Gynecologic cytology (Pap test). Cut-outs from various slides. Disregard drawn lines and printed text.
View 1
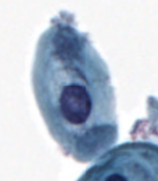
{"finding": "squamous metaplasia", "category": "non-neoplastic finding"}
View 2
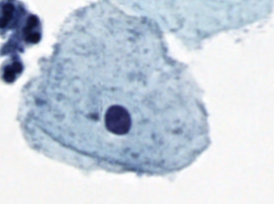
{"finding": "intermediate squamous cell(s)", "category": "normal cellular component"}
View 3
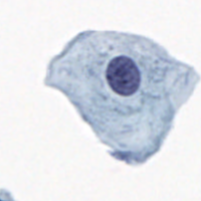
{"finding": "intermediate squamous cell(s)", "category": "normal cellular component"}
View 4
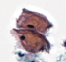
{"finding": "superficial squamous cell(s)", "category": "normal cellular component"}
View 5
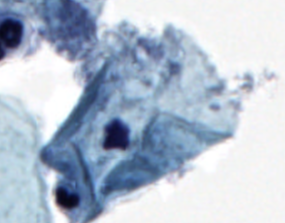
{"finding": "Gardnerella vaginalis", "category": "organism"}
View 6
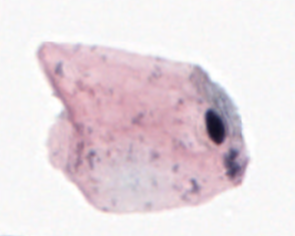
{"finding": "superficial squamous cell(s)", "category": "normal cellular component"}
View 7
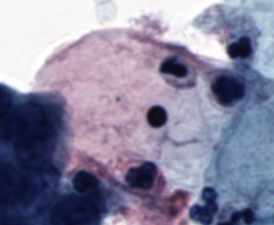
{"finding": "superficial squamous cell(s)", "category": "normal cellular component"}
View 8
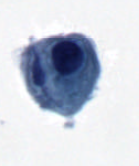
{"finding": "parabasal cell(s)", "category": "normal cellular component"}